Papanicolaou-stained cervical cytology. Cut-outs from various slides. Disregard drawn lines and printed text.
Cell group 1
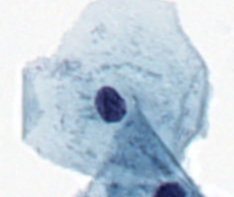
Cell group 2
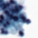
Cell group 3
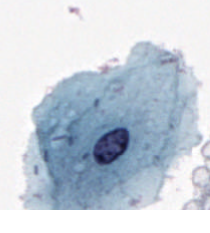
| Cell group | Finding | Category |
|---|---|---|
| 1 | intermediate squamous cell(s) | normal cellular component |
| 2 | neutrophil(s) | - |
| 3 | intermediate squamous cell(s) | normal cellular component |